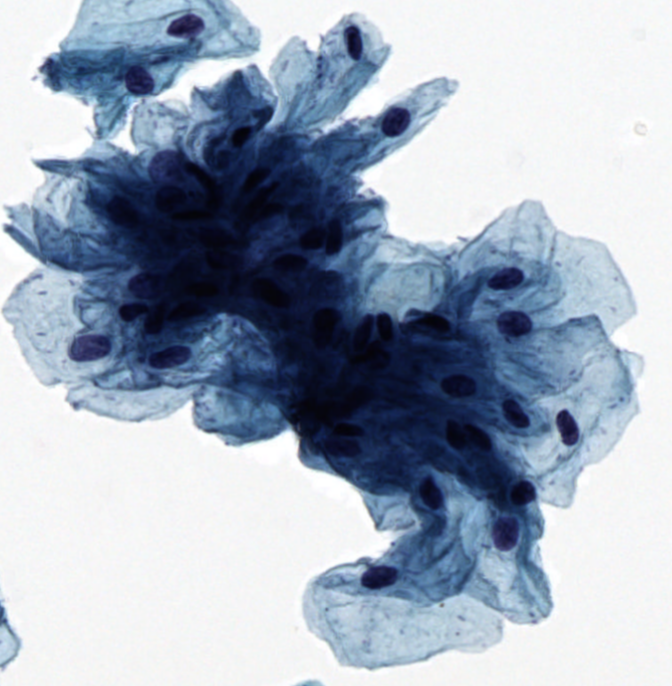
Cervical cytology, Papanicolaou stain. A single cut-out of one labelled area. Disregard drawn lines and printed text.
{"finding": "intermediate squamous cell(s)", "category": "normal cellular component"}